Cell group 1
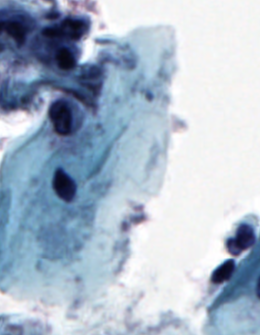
Cervical Pap test under the microscope.
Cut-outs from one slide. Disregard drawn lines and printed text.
Finding: superficial squamous cell(s)
Category: normal cellular component
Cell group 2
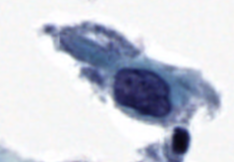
Finding: atypical squamous cells, cannot exclude HSIL (ASC-H)
Category: epithelial cell abnormality, squamous
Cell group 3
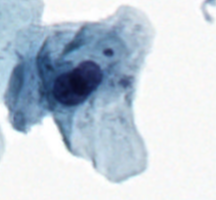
Finding: ASC-US
Category: epithelial cell abnormality, squamous